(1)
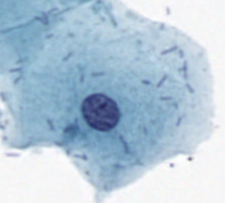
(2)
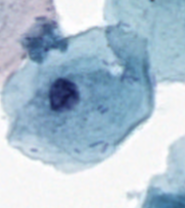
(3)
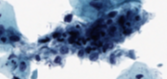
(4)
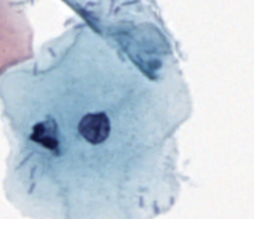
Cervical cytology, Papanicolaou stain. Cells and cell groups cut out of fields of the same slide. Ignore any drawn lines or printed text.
Image 1: intermediate squamous cell(s)
Image 2: intermediate squamous cell(s)
Image 3: tubal metaplasia
Image 4: intermediate squamous cell(s)